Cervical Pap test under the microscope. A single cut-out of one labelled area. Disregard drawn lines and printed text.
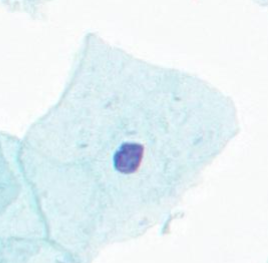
Seen here: intermediate squamous cell(s) (category: normal cellular component).